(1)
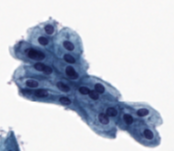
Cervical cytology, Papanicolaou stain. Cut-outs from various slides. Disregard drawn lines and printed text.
Seen here: atypical squamous cells of undetermined significance (ASC-US) (category: epithelial cell abnormality, squamous).
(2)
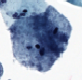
Gardnerella vaginalis (shift in flora suggestive of bacterial vaginosis). Category: organism.
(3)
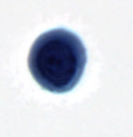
Seen here: ASC-H (category: epithelial cell abnormality, squamous).
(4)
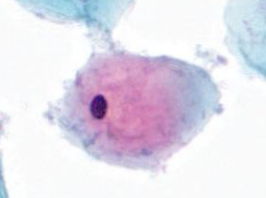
The finding here is superficial squamous cell(s).
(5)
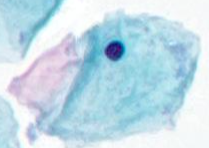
This shows superficial squamous cell(s).